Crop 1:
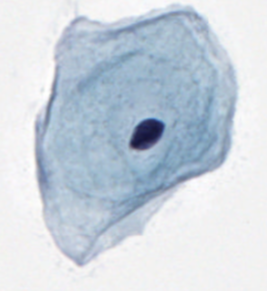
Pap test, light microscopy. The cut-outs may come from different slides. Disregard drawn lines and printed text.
This shows intermediate squamous cell(s).
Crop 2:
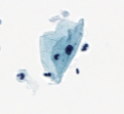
This shows intermediate squamous cell(s).
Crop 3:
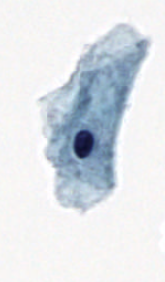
Interpretation: intermediate squamous cell(s).
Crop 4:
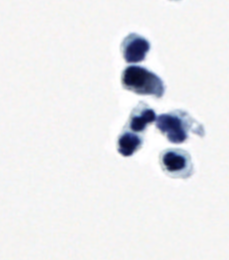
The finding here is neutrophil(s).
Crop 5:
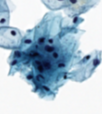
The finding here is ASC-US.
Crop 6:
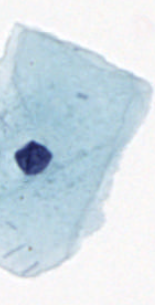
Read as intermediate squamous cell(s).